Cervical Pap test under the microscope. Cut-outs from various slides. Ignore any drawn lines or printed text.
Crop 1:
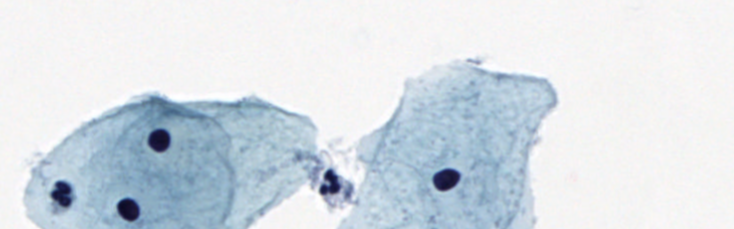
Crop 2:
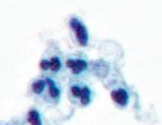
Crop 1: superficial squamous cell(s)
Crop 2: polymorphonuclear neutrophil(s)